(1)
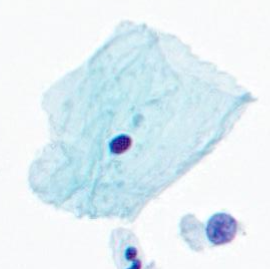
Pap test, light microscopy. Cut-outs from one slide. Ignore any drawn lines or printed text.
{"finding": "superficial squamous cell(s)", "category": "normal cellular component"}
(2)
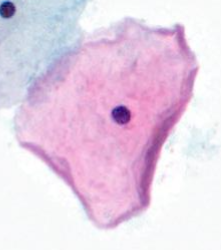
{"finding": "superficial squamous cell(s)", "category": "normal cellular component"}
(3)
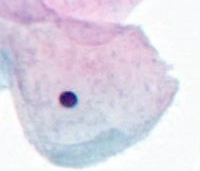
{"finding": "superficial squamous cell(s)", "category": "normal cellular component"}